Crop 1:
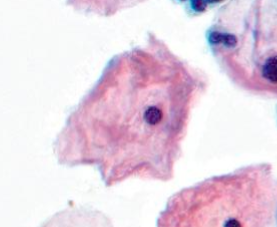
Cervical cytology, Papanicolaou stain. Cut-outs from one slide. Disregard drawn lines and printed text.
Read as superficial squamous cell(s).
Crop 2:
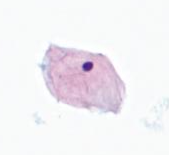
Superficial squamous cell(s). Category: normal cellular component.
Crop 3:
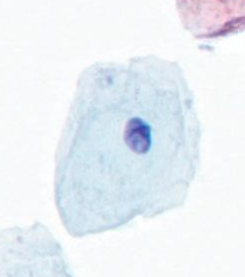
Seen here: intermediate squamous cell(s) (category: normal cellular component).
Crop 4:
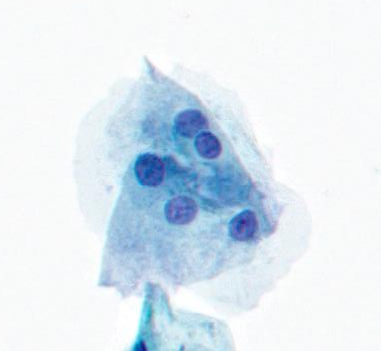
The finding here is intermediate squamous cell(s).